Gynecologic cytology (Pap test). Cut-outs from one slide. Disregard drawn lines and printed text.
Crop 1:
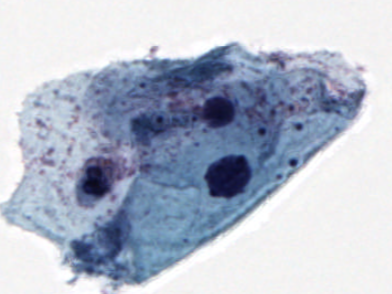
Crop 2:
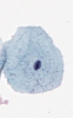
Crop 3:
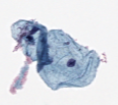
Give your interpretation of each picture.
Crop 1: ASC-US
Crop 2: intermediate squamous cell(s)
Crop 3: intermediate squamous cell(s)